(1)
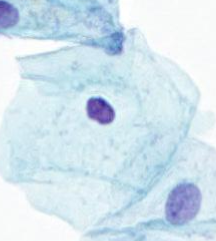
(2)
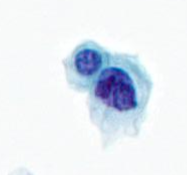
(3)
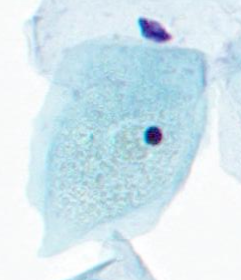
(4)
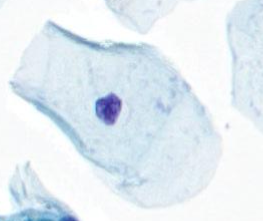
Papanicolaou-stained cervical cytology.
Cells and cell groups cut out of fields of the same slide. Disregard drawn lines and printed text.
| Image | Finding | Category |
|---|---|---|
| 1 | ASC-US | epithelial cell abnormality, squamous |
| 2 | low-grade squamous intraepithelial lesion (LSIL) | epithelial cell abnormality, squamous |
| 3 | superficial squamous cell(s) | normal cellular component |
| 4 | ASC-US | epithelial cell abnormality, squamous |